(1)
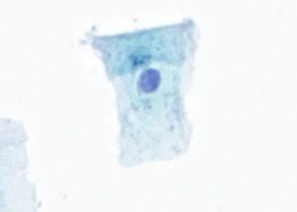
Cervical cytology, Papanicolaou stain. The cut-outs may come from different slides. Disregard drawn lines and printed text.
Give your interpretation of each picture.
Intermediate squamous cell(s).
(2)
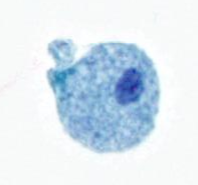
Seen here: Gardnerella vaginalis (category: organism).
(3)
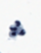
The finding here is polymorphonuclear neutrophil(s).
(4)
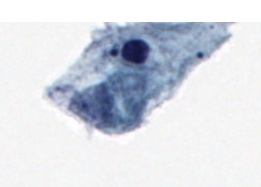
The finding here is Gardnerella vaginalis.
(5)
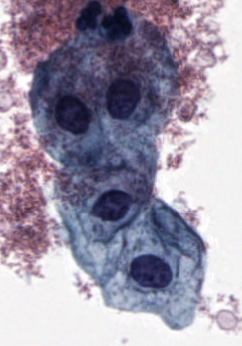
Seen here: intermediate squamous cell(s) (category: normal cellular component).